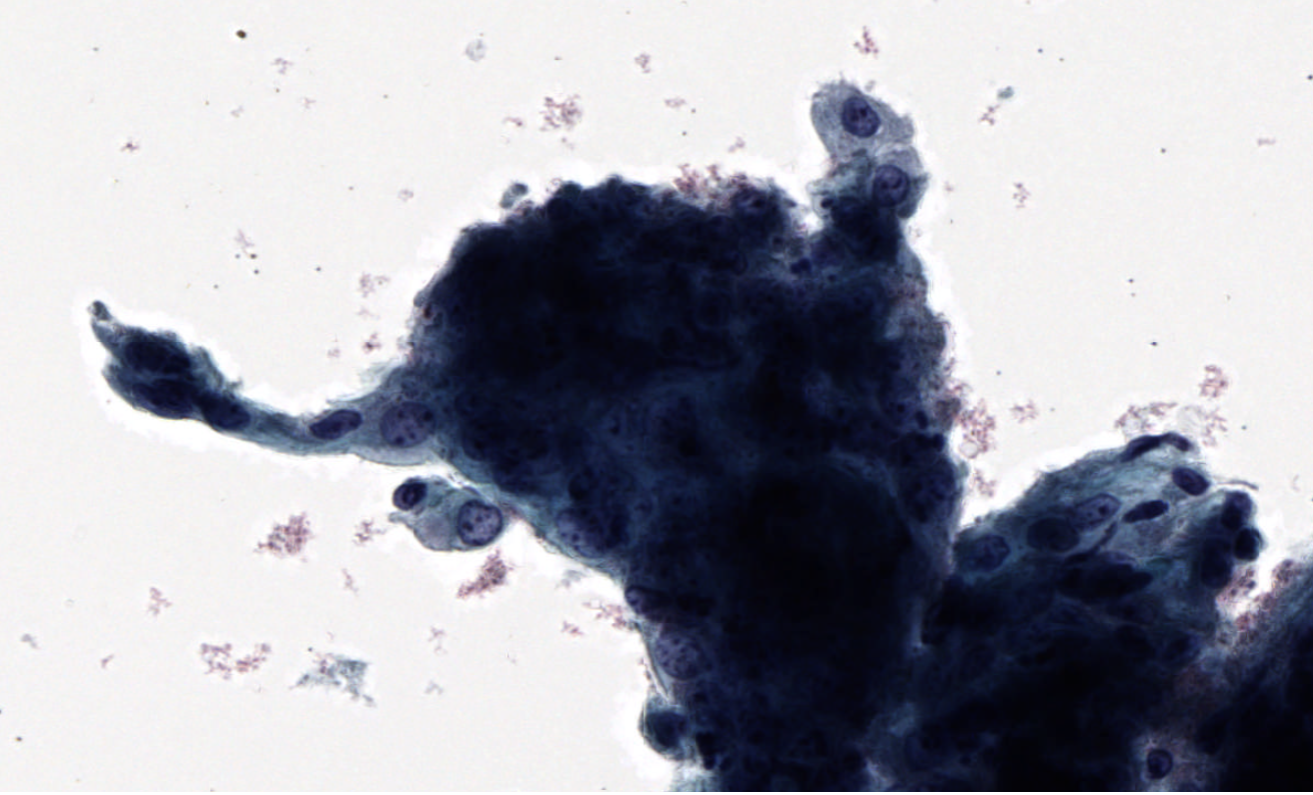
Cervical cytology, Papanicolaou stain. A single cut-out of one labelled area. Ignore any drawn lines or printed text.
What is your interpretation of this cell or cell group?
Seen here: atypical endocervical cells, NOS (category: epithelial cell abnormality, glandular).